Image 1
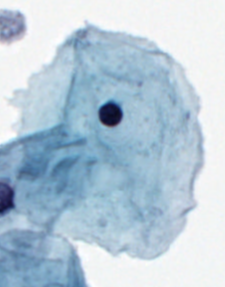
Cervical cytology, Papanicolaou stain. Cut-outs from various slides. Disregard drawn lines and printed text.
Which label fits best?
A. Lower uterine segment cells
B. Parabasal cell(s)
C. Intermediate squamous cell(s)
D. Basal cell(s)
C. Intermediate squamous cell(s)
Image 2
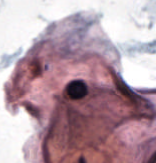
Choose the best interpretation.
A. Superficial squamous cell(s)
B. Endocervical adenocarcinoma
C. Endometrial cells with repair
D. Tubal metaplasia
A. Superficial squamous cell(s)